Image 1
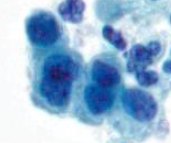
Papanicolaou-stained cervical cytology.
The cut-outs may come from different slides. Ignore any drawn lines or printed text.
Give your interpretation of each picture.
This shows high-grade squamous intraepithelial lesion (HSIL).
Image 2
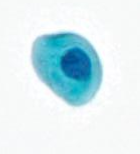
Interpretation: squamous metaplasia.